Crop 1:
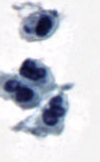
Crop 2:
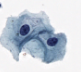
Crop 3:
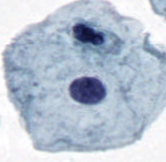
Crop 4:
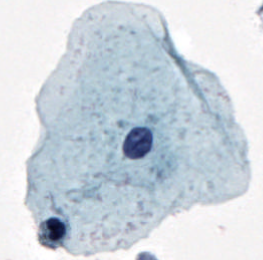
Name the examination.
Cervical Pap test under the microscope.
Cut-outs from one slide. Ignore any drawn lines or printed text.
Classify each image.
Crop 1: polymorphonuclear neutrophil(s)
Crop 2: ASC-US
Crop 3: intermediate squamous cell(s)
Crop 4: intermediate squamous cell(s)